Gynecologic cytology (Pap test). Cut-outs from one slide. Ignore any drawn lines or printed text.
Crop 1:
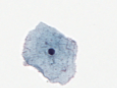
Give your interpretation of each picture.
The finding here is superficial squamous cell(s).
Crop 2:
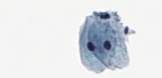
Read as intermediate squamous cell(s).
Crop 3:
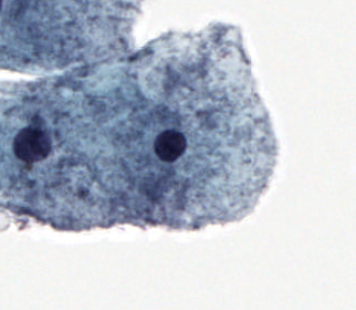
Read as Gardnerella vaginalis.
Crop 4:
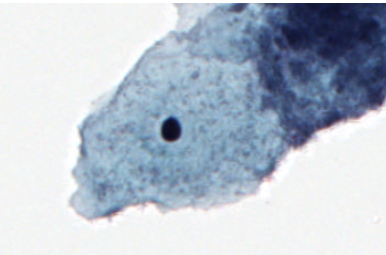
This shows superficial squamous cell(s).
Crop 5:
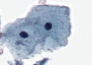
Intermediate squamous cell(s).
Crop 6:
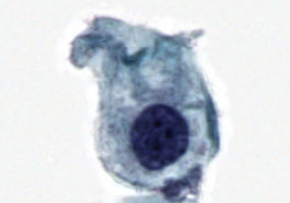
This shows atypical squamous cells, cannot exclude HSIL (ASC-H).
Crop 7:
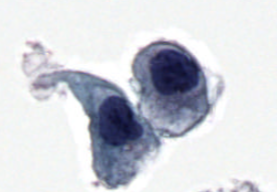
The finding here is HSIL.
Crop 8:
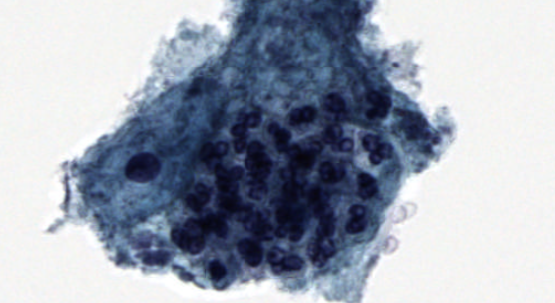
The finding here is endocervical cell(s).